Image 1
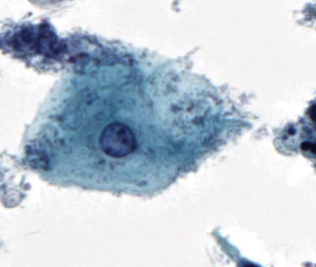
Cervical cytology, Papanicolaou stain.
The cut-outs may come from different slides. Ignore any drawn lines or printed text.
{"finding": "intermediate squamous cell(s)", "category": "normal cellular component"}
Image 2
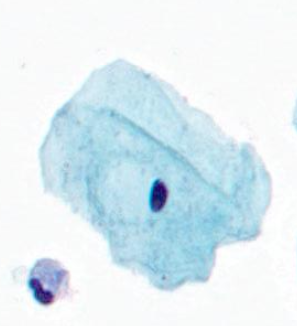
{"finding": "superficial squamous cell(s)", "category": "normal cellular component"}
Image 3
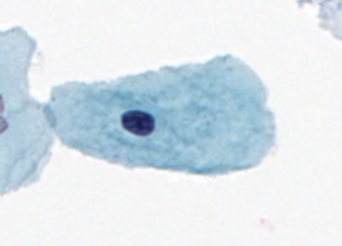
{"finding": "intermediate squamous cell(s)", "category": "normal cellular component"}